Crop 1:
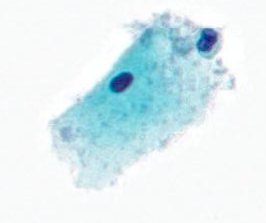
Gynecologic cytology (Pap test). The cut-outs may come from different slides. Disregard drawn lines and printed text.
This shows superficial squamous cell(s).
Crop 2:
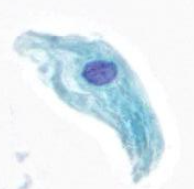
The finding here is intermediate squamous cell(s).
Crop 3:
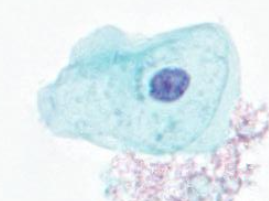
This shows intermediate squamous cell(s).
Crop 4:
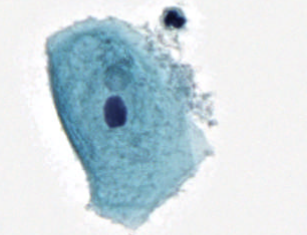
Read as superficial squamous cell(s).
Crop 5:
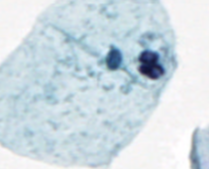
Superficial squamous cell(s). Category: normal cellular component.